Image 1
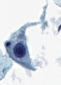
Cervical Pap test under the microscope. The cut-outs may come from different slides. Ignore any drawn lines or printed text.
{"finding": "LSIL", "category": "epithelial cell abnormality, squamous"}
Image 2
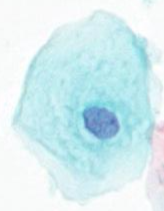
{"finding": "intermediate squamous cell(s)", "category": "normal cellular component"}